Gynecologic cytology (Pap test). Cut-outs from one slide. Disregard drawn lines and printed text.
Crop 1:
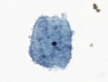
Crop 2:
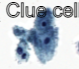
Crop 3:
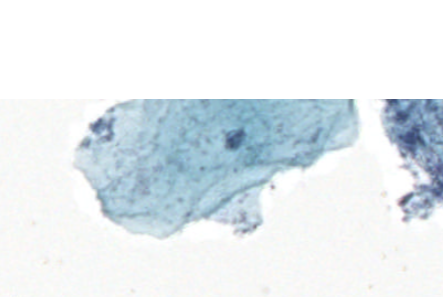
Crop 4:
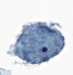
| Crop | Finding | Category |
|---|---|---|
| 1 | Gardnerella vaginalis | organism |
| 2 | Gardnerella vaginalis | organism |
| 3 | superficial squamous cell(s) | normal cellular component |
| 4 | Gardnerella vaginalis | organism |